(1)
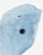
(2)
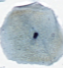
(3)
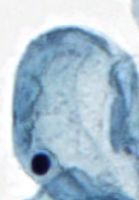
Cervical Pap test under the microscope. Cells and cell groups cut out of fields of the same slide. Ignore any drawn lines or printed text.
Image 1: superficial squamous cell(s)
Image 2: superficial squamous cell(s)
Image 3: superficial squamous cell(s)